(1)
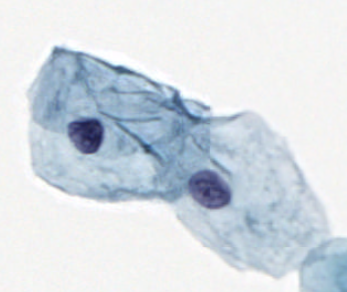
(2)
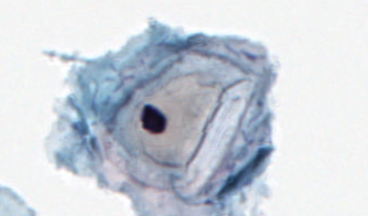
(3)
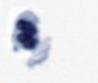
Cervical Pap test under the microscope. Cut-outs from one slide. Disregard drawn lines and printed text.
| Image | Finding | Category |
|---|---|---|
| 1 | intermediate squamous cell(s) | normal cellular component |
| 2 | superficial squamous cell(s) | normal cellular component |
| 3 | polymorphonuclear neutrophil(s) | - |